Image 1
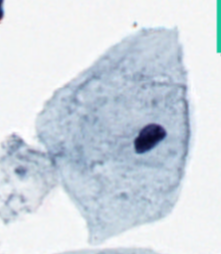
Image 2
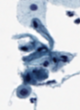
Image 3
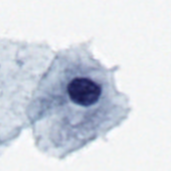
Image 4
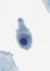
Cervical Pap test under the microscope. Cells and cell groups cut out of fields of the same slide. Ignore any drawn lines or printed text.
Image 1: superficial squamous cell(s)
Image 2: squamous metaplasia
Image 3: superficial squamous cell(s)
Image 4: squamous metaplasia